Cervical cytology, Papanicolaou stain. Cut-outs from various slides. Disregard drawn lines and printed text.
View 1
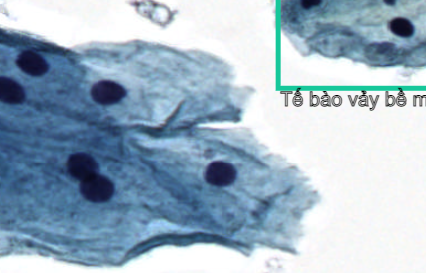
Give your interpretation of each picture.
Intermediate squamous cell(s). Category: normal cellular component.
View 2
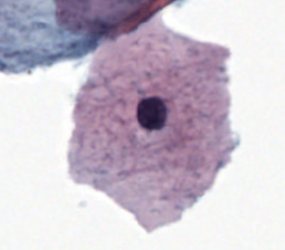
Interpretation: Gardnerella vaginalis.
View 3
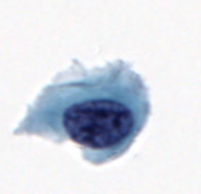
The finding here is LSIL.